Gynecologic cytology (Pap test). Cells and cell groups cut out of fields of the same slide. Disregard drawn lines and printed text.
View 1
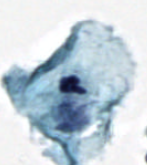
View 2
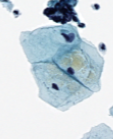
{"view_1": "intermediate squamous cell(s)", "view_2": "intermediate squamous cell(s)"}